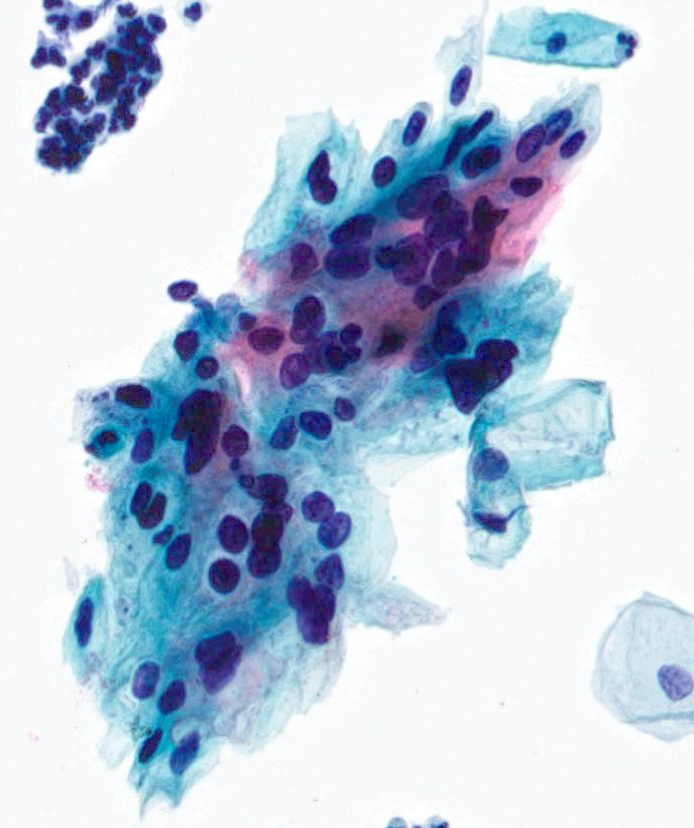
Gynecologic cytology (Pap test).
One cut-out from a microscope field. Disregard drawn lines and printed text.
Finding: atypical squamous cells of undetermined significance (ASC-US)
Category: epithelial cell abnormality, squamous